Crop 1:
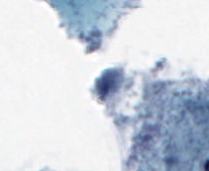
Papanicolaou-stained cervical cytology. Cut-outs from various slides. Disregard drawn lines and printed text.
This shows Trichomonas vaginalis.
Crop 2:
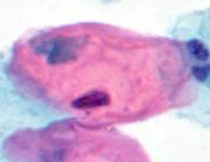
Superficial squamous cell(s). Category: normal cellular component.
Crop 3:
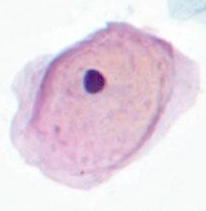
This shows superficial squamous cell(s).
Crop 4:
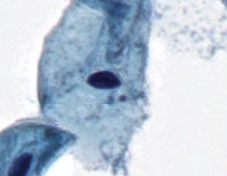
Read as superficial squamous cell(s).
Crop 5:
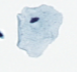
Read as intermediate squamous cell(s).
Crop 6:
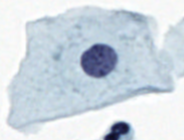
Interpretation: intermediate squamous cell(s).